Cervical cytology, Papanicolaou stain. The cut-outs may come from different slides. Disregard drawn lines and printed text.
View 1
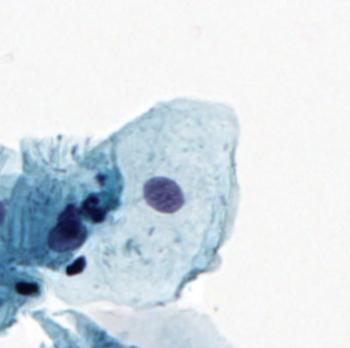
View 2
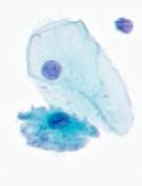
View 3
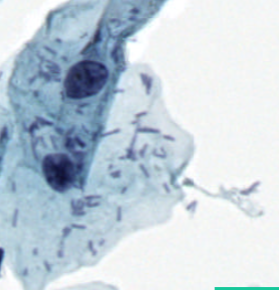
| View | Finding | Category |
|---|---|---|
| 1 | intermediate squamous cell(s) | normal cellular component |
| 2 | intermediate squamous cell(s) | normal cellular component |
| 3 | intermediate squamous cell(s) | normal cellular component |